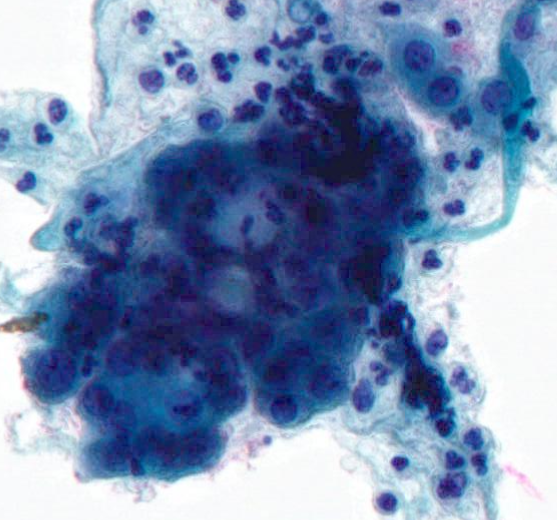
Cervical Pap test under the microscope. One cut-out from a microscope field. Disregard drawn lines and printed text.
{"finding": "squamous metaplasia", "category": "non-neoplastic finding"}